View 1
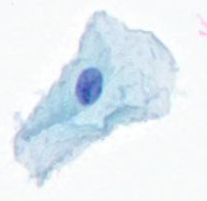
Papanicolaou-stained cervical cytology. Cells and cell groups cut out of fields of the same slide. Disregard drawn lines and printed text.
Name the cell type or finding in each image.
This shows intermediate squamous cell(s).
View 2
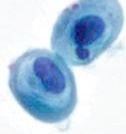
Interpretation: atypical squamous cells of undetermined significance (ASC-US).
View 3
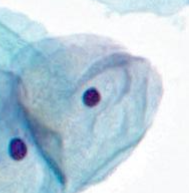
Superficial squamous cell(s).
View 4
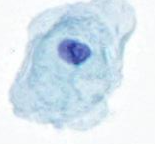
This shows intermediate squamous cell(s).
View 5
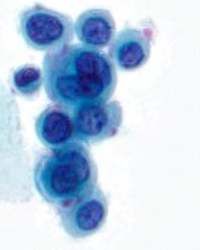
High-grade squamous intraepithelial lesion (HSIL). Category: epithelial cell abnormality, squamous.
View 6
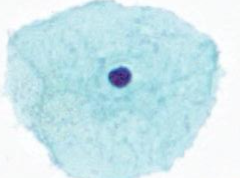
Superficial squamous cell(s). Category: normal cellular component.